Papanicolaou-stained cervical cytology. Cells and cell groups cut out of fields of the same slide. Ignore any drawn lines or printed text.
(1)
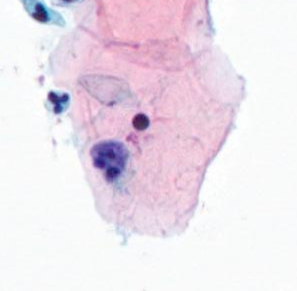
Superficial squamous cell(s). Category: normal cellular component.
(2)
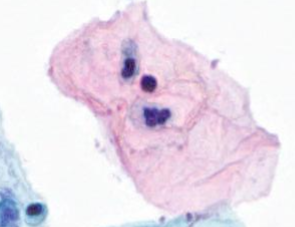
Interpretation: superficial squamous cell(s).